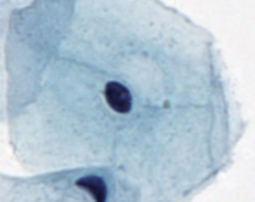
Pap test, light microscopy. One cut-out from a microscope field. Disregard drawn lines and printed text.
Finding: superficial squamous cell(s)
Category: normal cellular component